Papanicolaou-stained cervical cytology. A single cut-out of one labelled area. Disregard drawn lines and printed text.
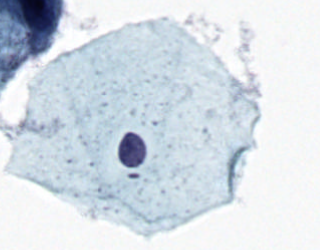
Finding: superficial squamous cell(s)
Category: normal cellular component